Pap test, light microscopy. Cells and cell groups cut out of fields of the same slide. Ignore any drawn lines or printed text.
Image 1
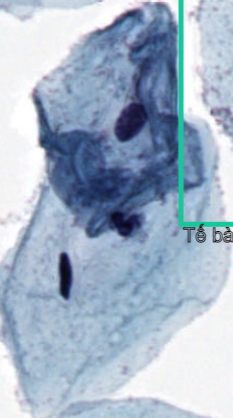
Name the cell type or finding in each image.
Intermediate squamous cell(s). Category: normal cellular component.
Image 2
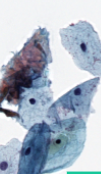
The finding here is intermediate squamous cell(s).